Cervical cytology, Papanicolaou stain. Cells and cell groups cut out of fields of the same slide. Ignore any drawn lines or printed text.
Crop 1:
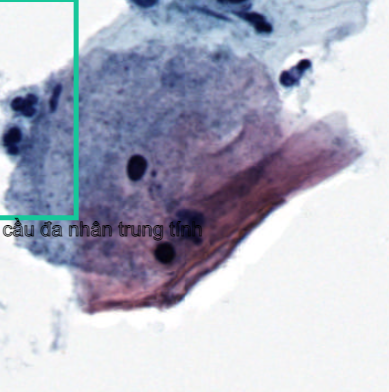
Gardnerella vaginalis. Category: organism.
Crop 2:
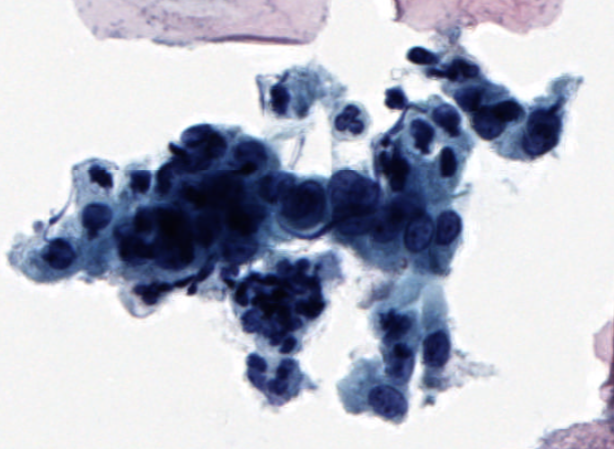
The finding here is endocervical cell(s).
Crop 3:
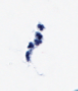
Interpretation: neutrophil(s).
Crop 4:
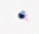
This shows neutrophil(s).